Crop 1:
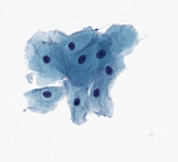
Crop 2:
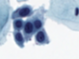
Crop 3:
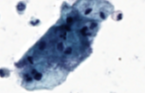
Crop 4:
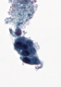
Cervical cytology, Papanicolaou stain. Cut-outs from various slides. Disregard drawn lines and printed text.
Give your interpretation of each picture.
Crop 1: intermediate squamous cell(s)
Crop 2: squamous metaplasia
Crop 3: Gardnerella vaginalis (shift in flora suggestive of bacterial vaginosis)
Crop 4: endocervical glandular cell(s)